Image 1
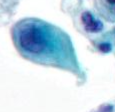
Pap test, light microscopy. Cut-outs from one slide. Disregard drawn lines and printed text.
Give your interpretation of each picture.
Squamous metaplasia.
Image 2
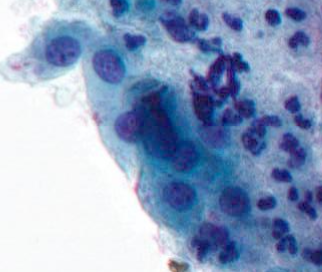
Squamous metaplasia.
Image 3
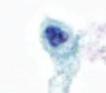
Polymorphonuclear neutrophil(s).
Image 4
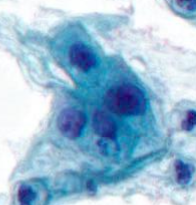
Low-grade squamous intraepithelial lesion (LSIL). Category: epithelial cell abnormality, squamous.
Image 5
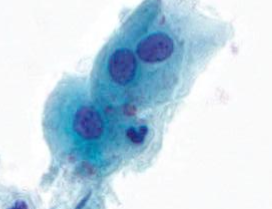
Seen here: squamous metaplasia (category: non-neoplastic finding).
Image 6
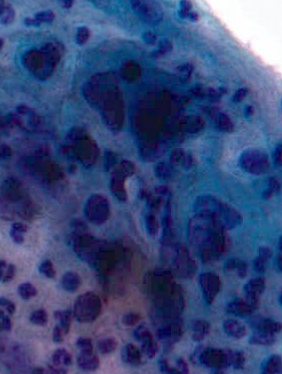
The finding here is squamous cell carcinoma (SCC).